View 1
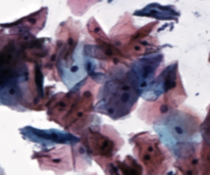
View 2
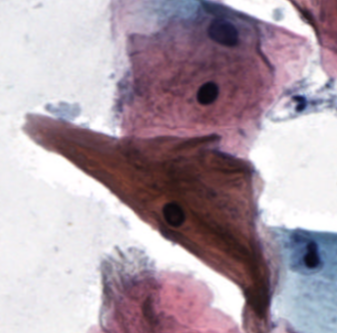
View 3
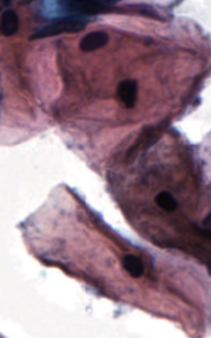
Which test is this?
Cervical cytology, Papanicolaou stain.
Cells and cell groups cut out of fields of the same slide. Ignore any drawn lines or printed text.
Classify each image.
View 1: Candida spp.
View 2: superficial squamous cell(s)
View 3: superficial squamous cell(s)